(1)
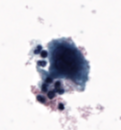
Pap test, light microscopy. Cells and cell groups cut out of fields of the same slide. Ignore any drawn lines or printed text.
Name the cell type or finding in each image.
Cell(s) infected with herpes simplex virus (HSV).
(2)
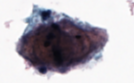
Read as shift in flora suggestive of bacterial vaginosis.
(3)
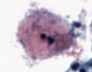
Shift in flora suggestive of bacterial vaginosis.
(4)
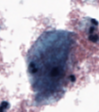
Shift in flora suggestive of bacterial vaginosis.
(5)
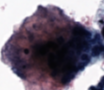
This shows shift in flora suggestive of bacterial vaginosis.
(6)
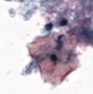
Shift in flora suggestive of bacterial vaginosis.